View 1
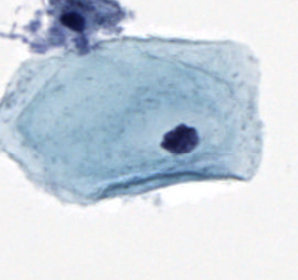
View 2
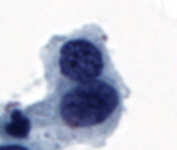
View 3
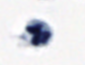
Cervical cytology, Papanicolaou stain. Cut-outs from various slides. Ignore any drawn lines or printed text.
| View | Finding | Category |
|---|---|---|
| 1 | intermediate squamous cell(s) | normal cellular component |
| 2 | HSIL | epithelial cell abnormality, squamous |
| 3 | neutrophil(s) | - |